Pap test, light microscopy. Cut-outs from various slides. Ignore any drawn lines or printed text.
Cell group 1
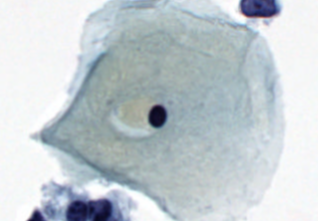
This shows superficial squamous cell(s).
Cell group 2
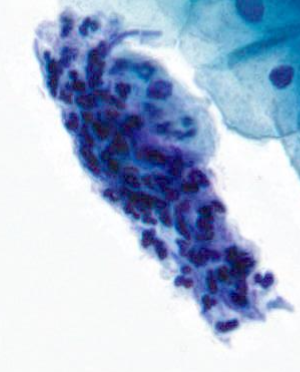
Neutrophil(s).
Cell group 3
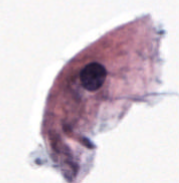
Superficial squamous cell(s). Category: normal cellular component.
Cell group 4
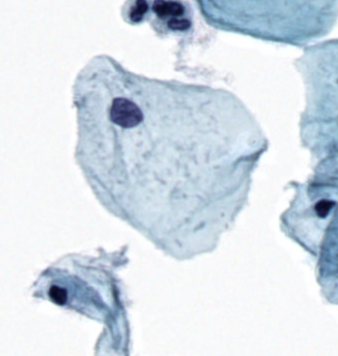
The finding here is intermediate squamous cell(s).